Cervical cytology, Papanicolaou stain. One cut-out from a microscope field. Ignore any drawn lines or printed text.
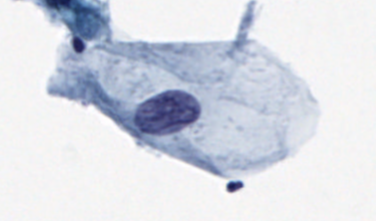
The finding here is intermediate squamous cell(s).